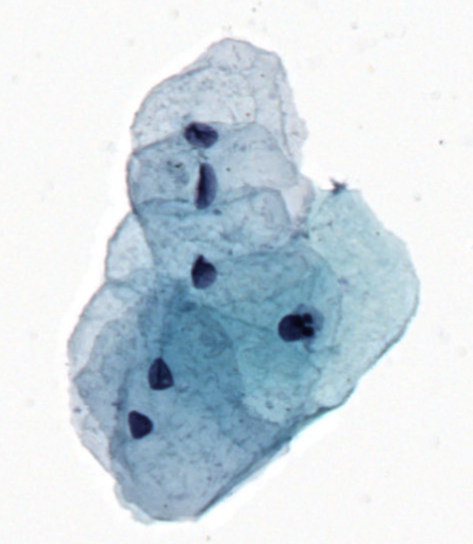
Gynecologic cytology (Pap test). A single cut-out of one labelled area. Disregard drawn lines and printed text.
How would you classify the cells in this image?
Read as superficial squamous cell(s).